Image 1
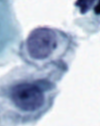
Cervical Pap test under the microscope.
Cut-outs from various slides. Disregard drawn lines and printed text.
Finding: basal cell(s)
Category: normal cellular component
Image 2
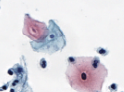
Finding: squamous cell(s) with a perinuclear halo
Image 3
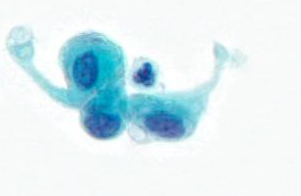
Finding: squamous metaplasia
Category: non-neoplastic finding